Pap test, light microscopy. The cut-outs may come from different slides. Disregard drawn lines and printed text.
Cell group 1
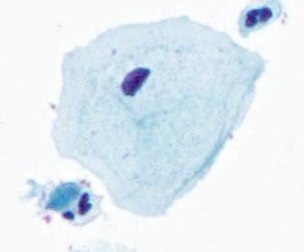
Seen here: intermediate squamous cell(s) (category: normal cellular component).
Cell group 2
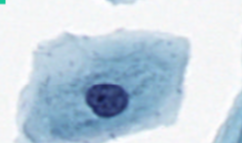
Intermediate squamous cell(s). Category: normal cellular component.
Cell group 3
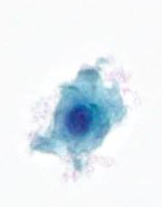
Interpretation: squamous metaplasia.